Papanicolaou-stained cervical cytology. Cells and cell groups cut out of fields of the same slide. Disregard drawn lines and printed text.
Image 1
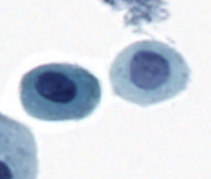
This shows atypical squamous cells, cannot exclude HSIL (ASC-H).
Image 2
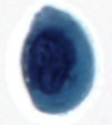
The finding here is high-grade squamous intraepithelial lesion (HSIL).
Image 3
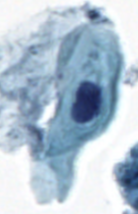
Seen here: intermediate squamous cell(s) (category: normal cellular component).
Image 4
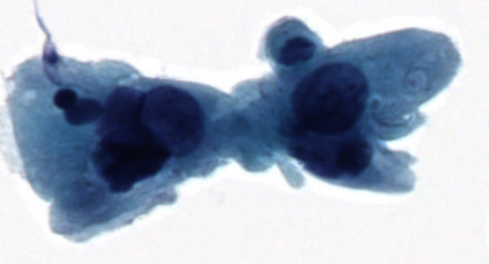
Read as high-grade squamous intraepithelial lesion (HSIL).
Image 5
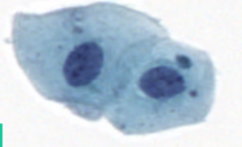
Interpretation: atypical squamous cells of undetermined significance (ASC-US).
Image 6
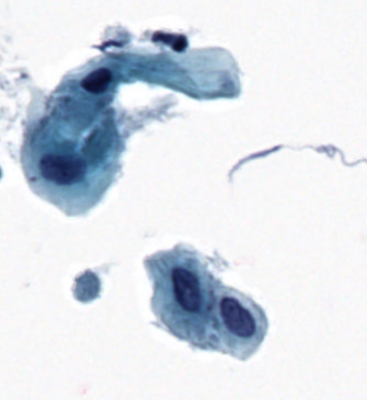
This shows atypical squamous cells of undetermined significance (ASC-US).